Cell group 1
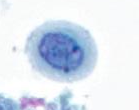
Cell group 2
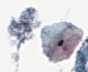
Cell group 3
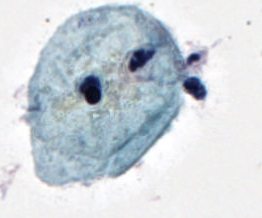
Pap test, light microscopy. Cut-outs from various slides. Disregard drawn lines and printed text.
Cell group 1: ASC-H
Cell group 2: superficial squamous cell(s)
Cell group 3: superficial squamous cell(s)